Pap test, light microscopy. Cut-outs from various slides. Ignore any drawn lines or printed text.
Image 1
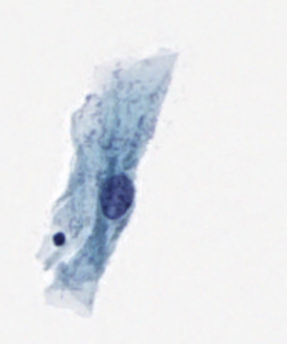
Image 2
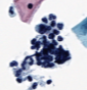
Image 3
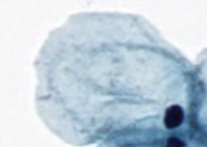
Image 1: intermediate squamous cell(s)
Image 2: polymorphonuclear neutrophil(s)
Image 3: superficial squamous cell(s)